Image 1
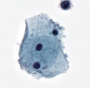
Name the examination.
Cervical cytology, Papanicolaou stain.
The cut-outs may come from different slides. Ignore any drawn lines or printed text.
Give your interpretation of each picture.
Read as shift in flora suggestive of bacterial vaginosis.
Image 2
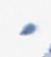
Read as Trichomonas vaginalis.